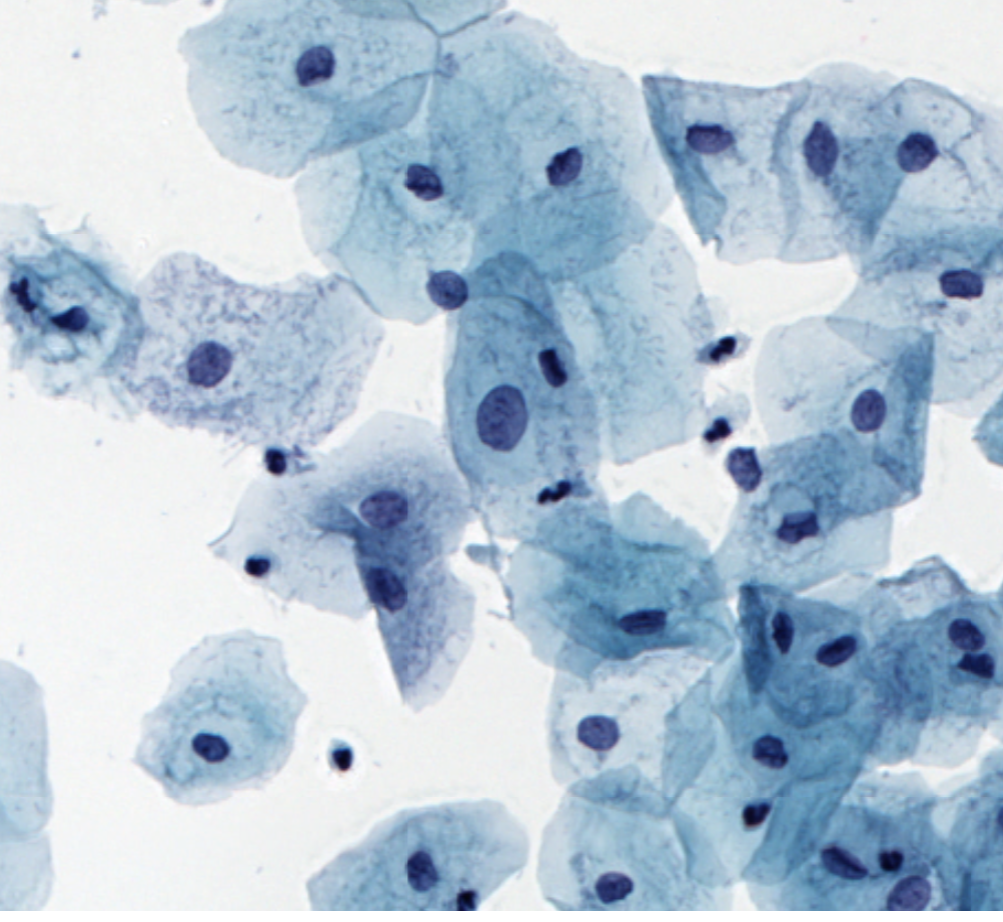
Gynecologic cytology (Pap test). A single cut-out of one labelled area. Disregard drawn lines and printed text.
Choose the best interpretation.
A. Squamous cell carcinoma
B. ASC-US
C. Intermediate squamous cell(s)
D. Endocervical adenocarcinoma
C. Intermediate squamous cell(s)